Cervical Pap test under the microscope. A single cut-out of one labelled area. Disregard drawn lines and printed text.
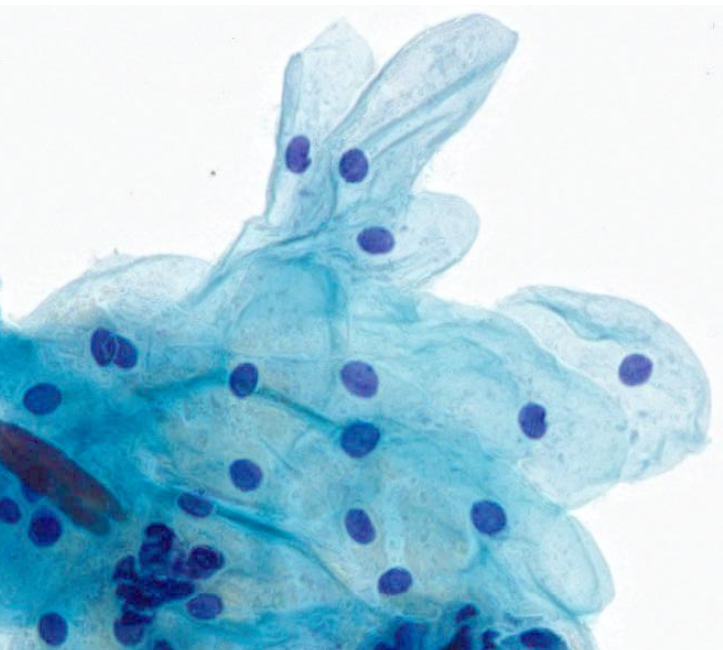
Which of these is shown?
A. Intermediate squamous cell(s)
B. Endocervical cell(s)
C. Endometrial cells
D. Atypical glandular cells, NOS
A. Intermediate squamous cell(s)